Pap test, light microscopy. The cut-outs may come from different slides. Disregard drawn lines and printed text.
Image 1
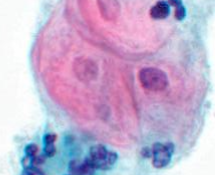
Interpretation: superficial squamous cell(s).
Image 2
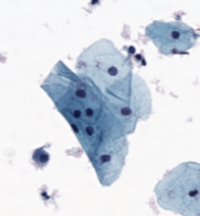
Intermediate squamous cell(s).
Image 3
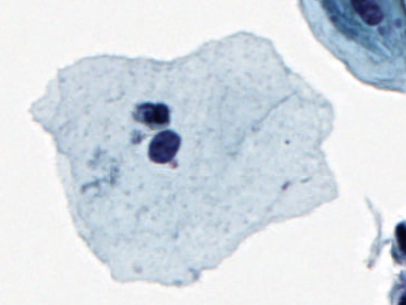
Intermediate squamous cell(s). Category: normal cellular component.
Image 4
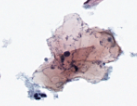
This shows keratotic change.
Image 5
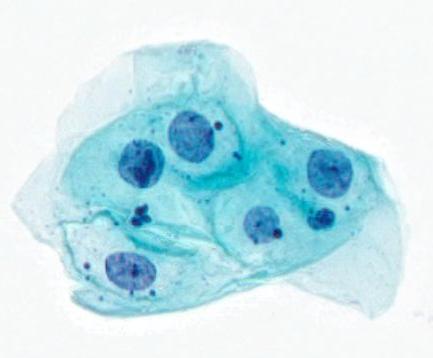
Low-grade squamous intraepithelial lesion (LSIL).